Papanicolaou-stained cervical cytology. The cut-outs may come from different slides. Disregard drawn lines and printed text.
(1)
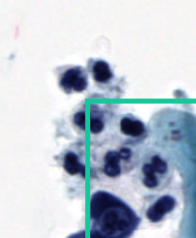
The finding here is neutrophil(s).
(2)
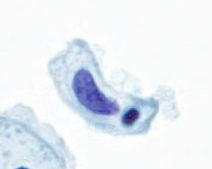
Seen here: low-grade squamous intraepithelial lesion (LSIL) (category: epithelial cell abnormality, squamous).
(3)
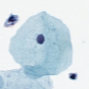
The finding here is intermediate squamous cell(s).
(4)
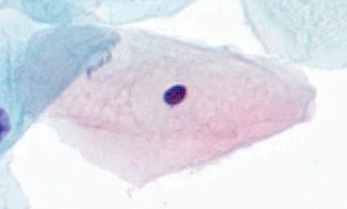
Superficial squamous cell(s).
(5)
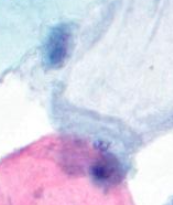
Seen here: Trichomonas vaginalis (category: organism).
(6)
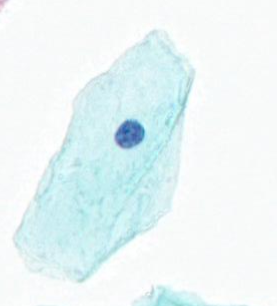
Seen here: intermediate squamous cell(s) (category: normal cellular component).